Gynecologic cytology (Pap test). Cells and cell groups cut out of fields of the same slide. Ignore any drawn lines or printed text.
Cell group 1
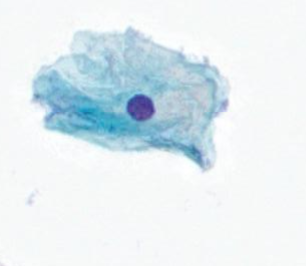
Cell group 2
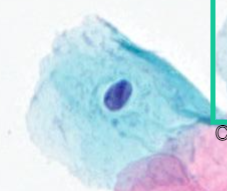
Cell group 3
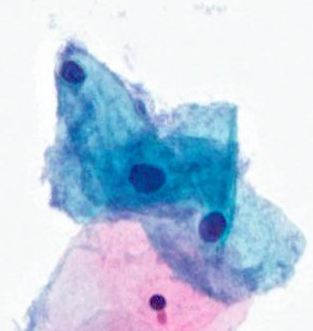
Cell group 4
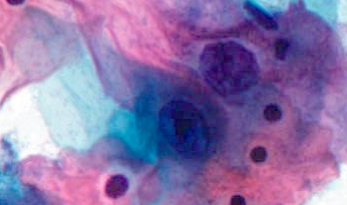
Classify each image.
Cell group 1: intermediate squamous cell(s)
Cell group 2: intermediate squamous cell(s)
Cell group 3: intermediate squamous cell(s)
Cell group 4: ASC-US